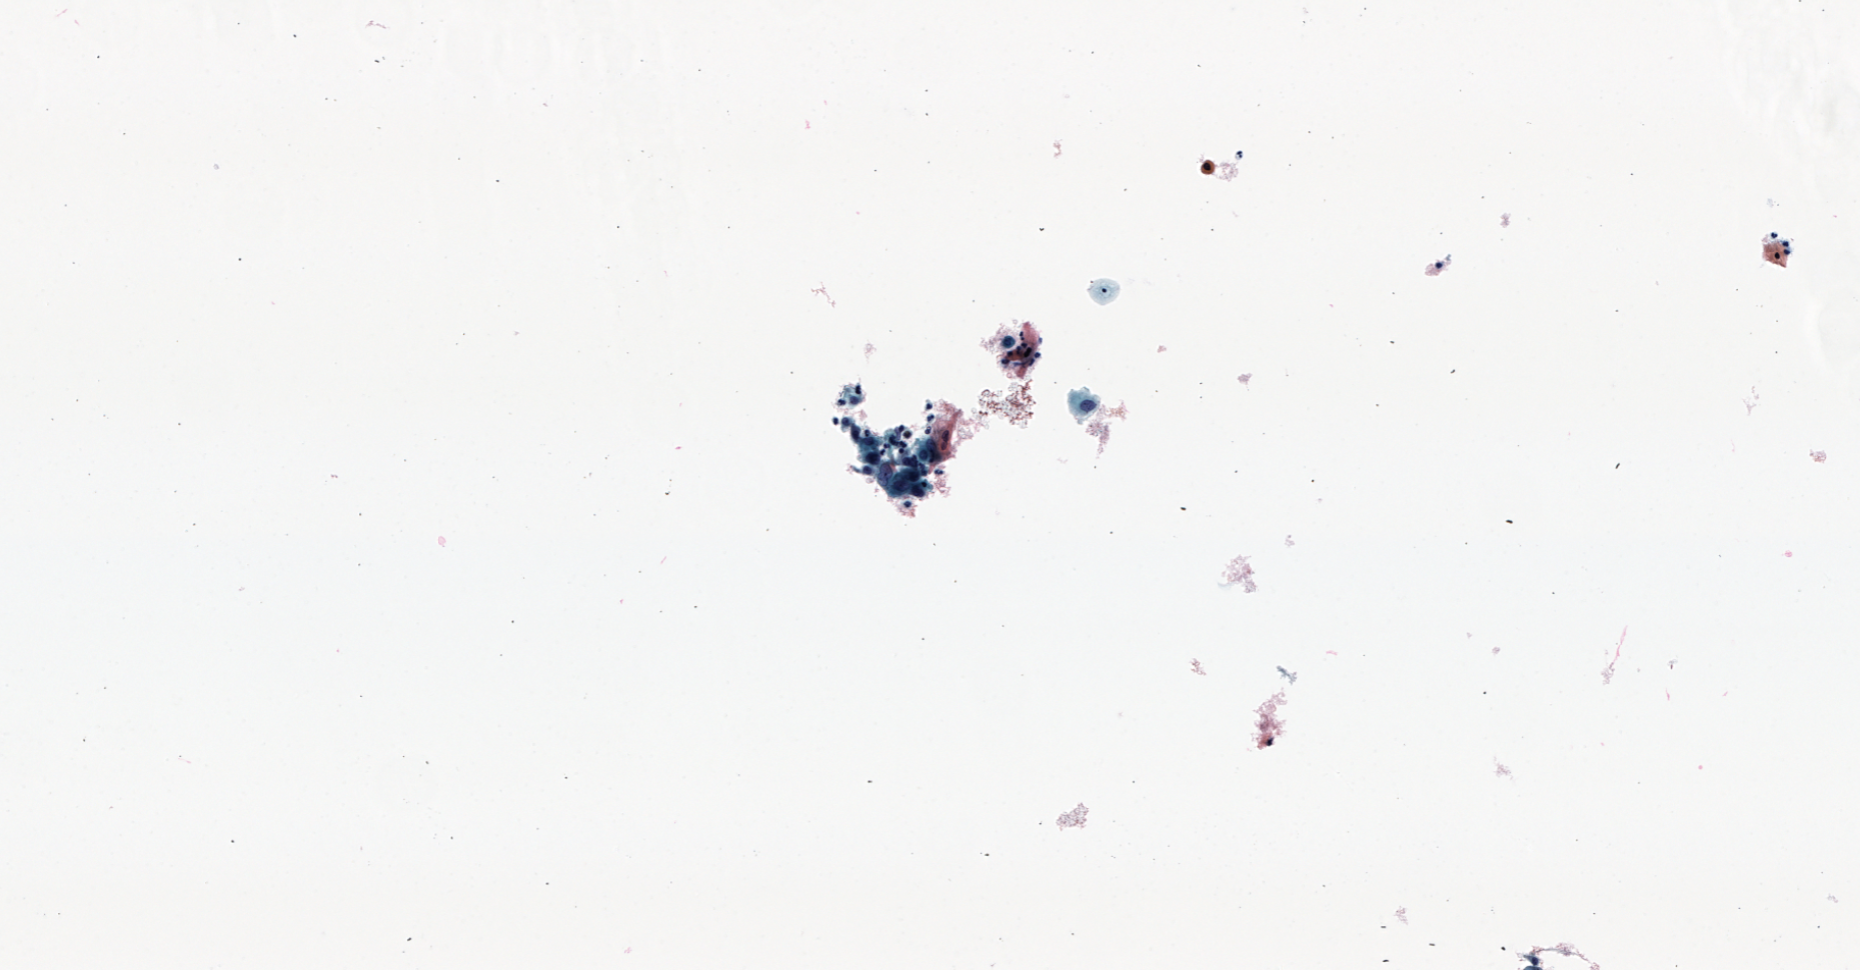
Papanicolaou-stained cervical cytology.
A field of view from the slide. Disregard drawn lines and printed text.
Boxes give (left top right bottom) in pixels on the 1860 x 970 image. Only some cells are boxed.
1. ASC-US: (1041 366 1142 459)
2. Atypical squamous cells, cannot exclude HSIL (ASC-H): (1189 140 1232 191)
3. Keratotic change: (1743 230 1793 274)